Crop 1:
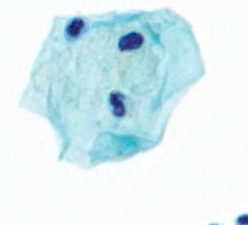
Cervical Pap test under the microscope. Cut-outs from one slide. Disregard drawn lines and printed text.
This shows superficial squamous cell(s).
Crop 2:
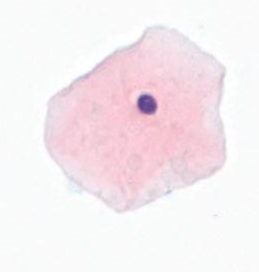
Superficial squamous cell(s). Category: normal cellular component.
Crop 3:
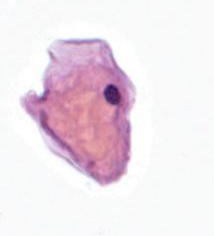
The finding here is superficial squamous cell(s).